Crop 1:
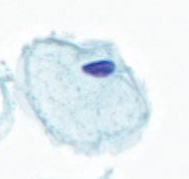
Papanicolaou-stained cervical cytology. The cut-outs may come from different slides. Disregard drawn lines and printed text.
Finding: intermediate squamous cell(s)
Category: normal cellular component
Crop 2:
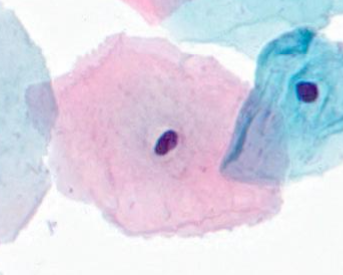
Finding: superficial squamous cell(s)
Category: normal cellular component
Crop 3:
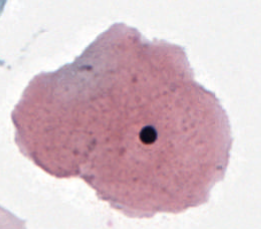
Finding: superficial squamous cell(s)
Category: normal cellular component
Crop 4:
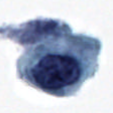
Finding: high-grade squamous intraepithelial lesion (HSIL)
Category: epithelial cell abnormality, squamous